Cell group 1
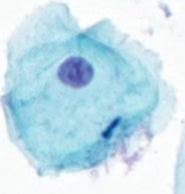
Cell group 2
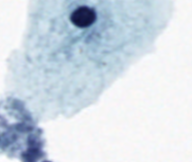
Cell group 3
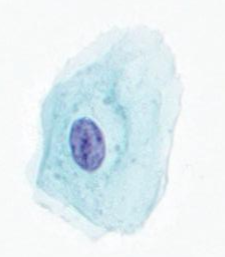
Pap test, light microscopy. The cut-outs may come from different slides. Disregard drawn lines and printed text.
Cell group 1: intermediate squamous cell(s)
Cell group 2: superficial squamous cell(s)
Cell group 3: intermediate squamous cell(s)